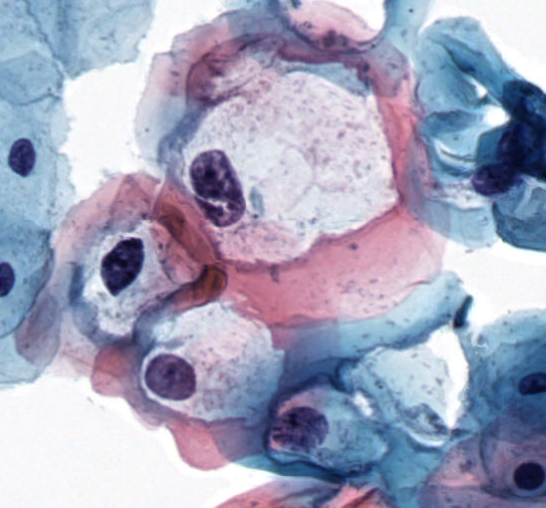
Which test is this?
Gynecologic cytology (Pap test).
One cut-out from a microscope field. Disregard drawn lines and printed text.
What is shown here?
Seen here: LSIL (category: epithelial cell abnormality, squamous).